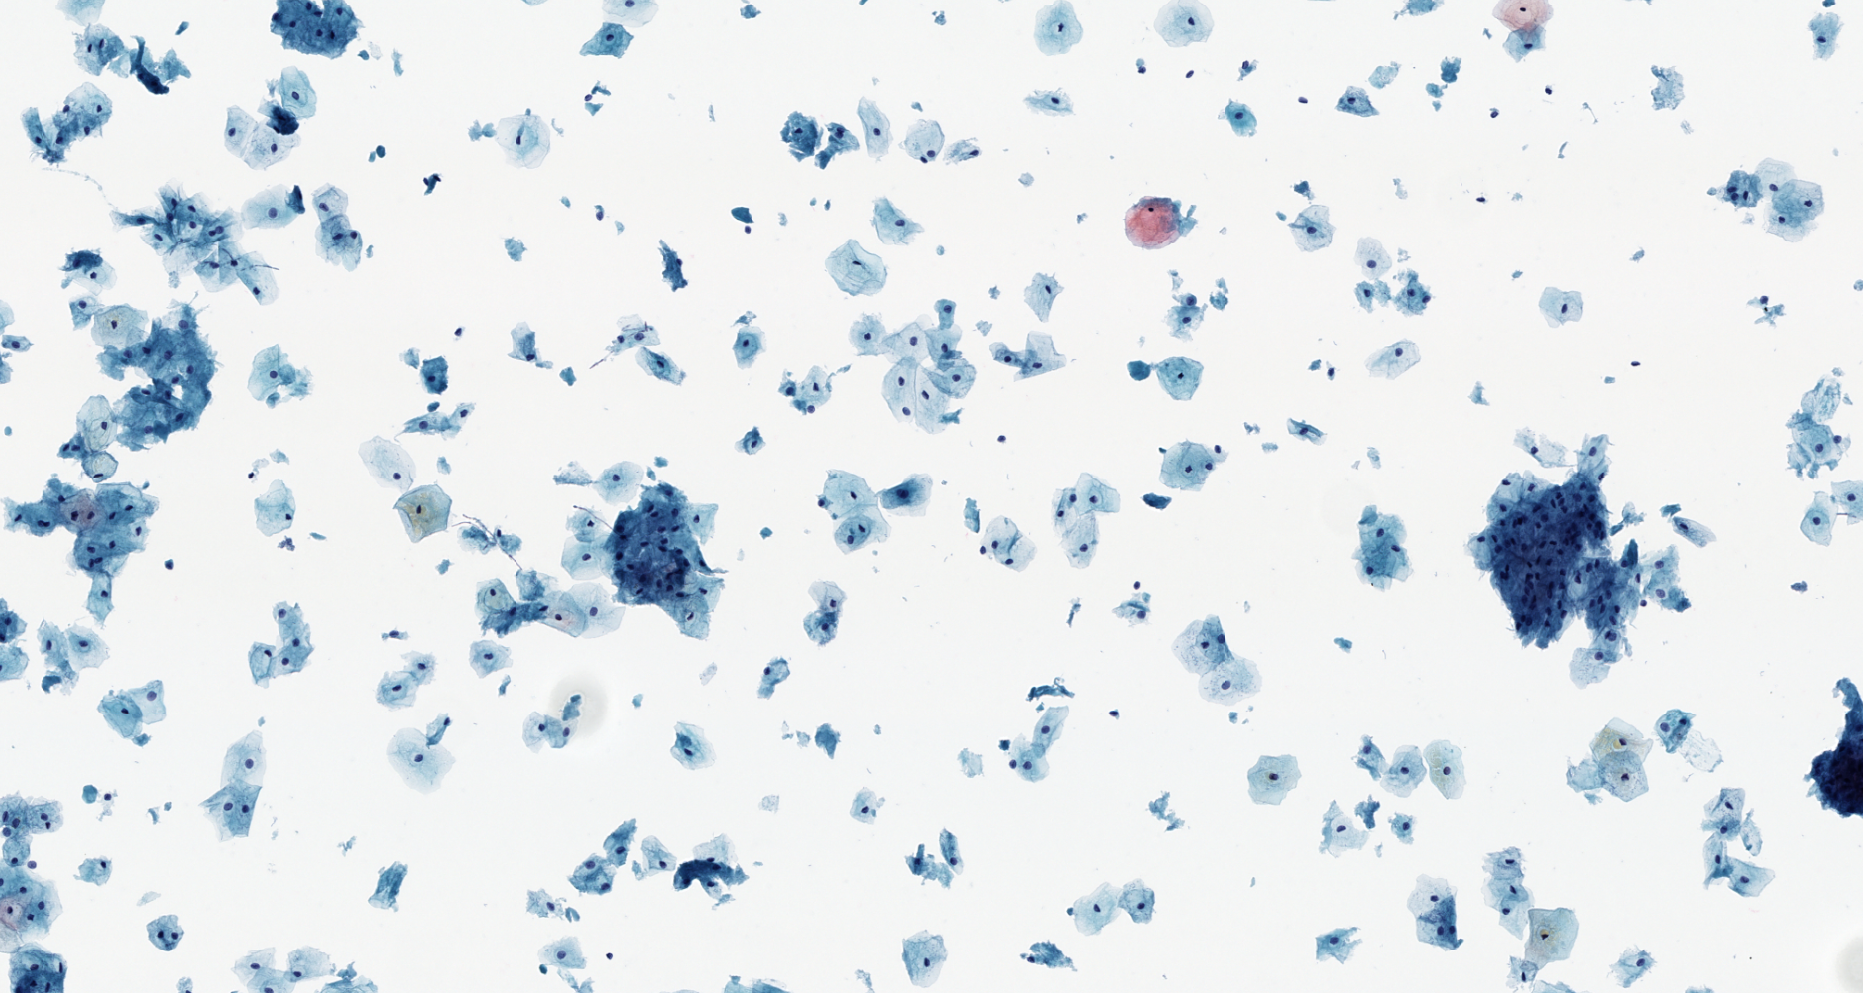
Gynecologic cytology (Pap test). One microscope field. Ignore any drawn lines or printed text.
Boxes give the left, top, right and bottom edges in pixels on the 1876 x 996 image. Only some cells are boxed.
1. Candida spp.: left=37, top=151, right=287, bottom=294
2. Candida spp.: left=444, top=491, right=544, bottom=582
3. Candida spp.: left=564, top=486, right=654, bottom=552
4. Candida spp.: left=587, top=297, right=665, bottom=377
5. Superficial squamous cell(s): left=804, top=227, right=912, bottom=305
6. Superficial squamous cell(s): left=1118, top=185, right=1189, bottom=266